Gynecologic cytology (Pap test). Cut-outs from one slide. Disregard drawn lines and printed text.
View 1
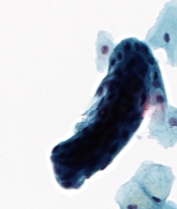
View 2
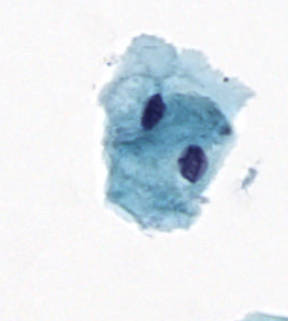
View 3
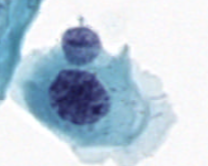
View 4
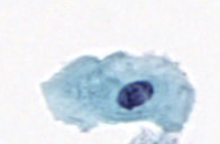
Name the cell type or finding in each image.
View 1: atypical squamous cells, cannot exclude HSIL (ASC-H)
View 2: intermediate squamous cell(s)
View 3: atypical squamous cells of undetermined significance (ASC-US)
View 4: intermediate squamous cell(s)